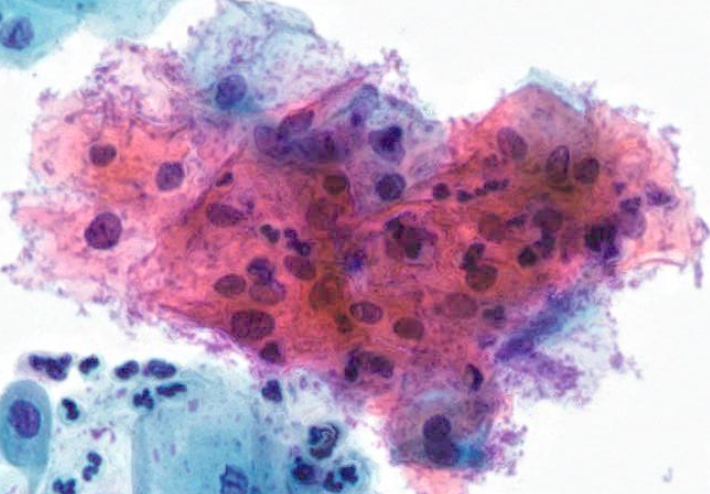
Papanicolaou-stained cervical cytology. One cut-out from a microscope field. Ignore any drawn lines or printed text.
This shows keratotic change.